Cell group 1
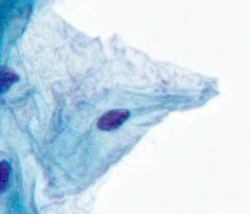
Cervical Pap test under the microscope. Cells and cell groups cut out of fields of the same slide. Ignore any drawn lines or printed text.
This shows atypical squamous cells of undetermined significance (ASC-US).
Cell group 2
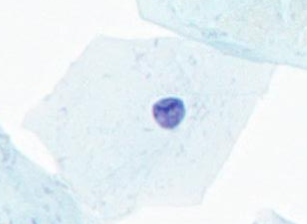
Seen here: atypical squamous cells of undetermined significance (ASC-US) (category: epithelial cell abnormality, squamous).
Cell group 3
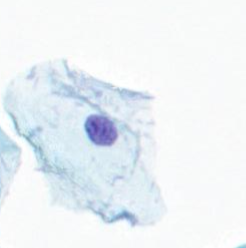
This shows low-grade squamous intraepithelial lesion (LSIL).
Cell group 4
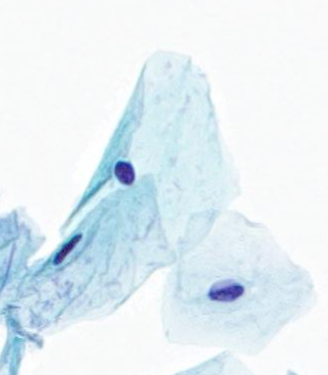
Read as atypical squamous cells of undetermined significance (ASC-US).
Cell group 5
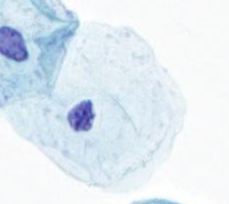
Interpretation: low-grade squamous intraepithelial lesion (LSIL).
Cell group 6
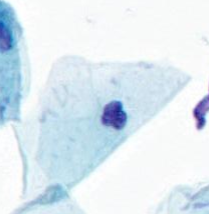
Read as atypical squamous cells of undetermined significance (ASC-US).